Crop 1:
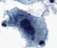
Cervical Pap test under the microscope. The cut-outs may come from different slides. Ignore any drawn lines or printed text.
{"finding": "LSIL", "category": "epithelial cell abnormality, squamous"}
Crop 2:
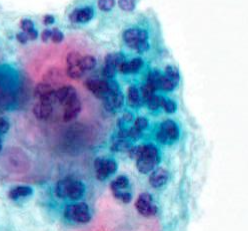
{"finding": "neutrophil(s)"}
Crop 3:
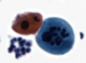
{"finding": "ASC-US", "category": "epithelial cell abnormality, squamous"}
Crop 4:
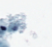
{"finding": "Trichomonas vaginalis", "category": "organism"}
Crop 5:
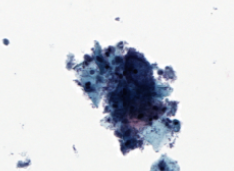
{"finding": "Gardnerella vaginalis", "category": "organism"}